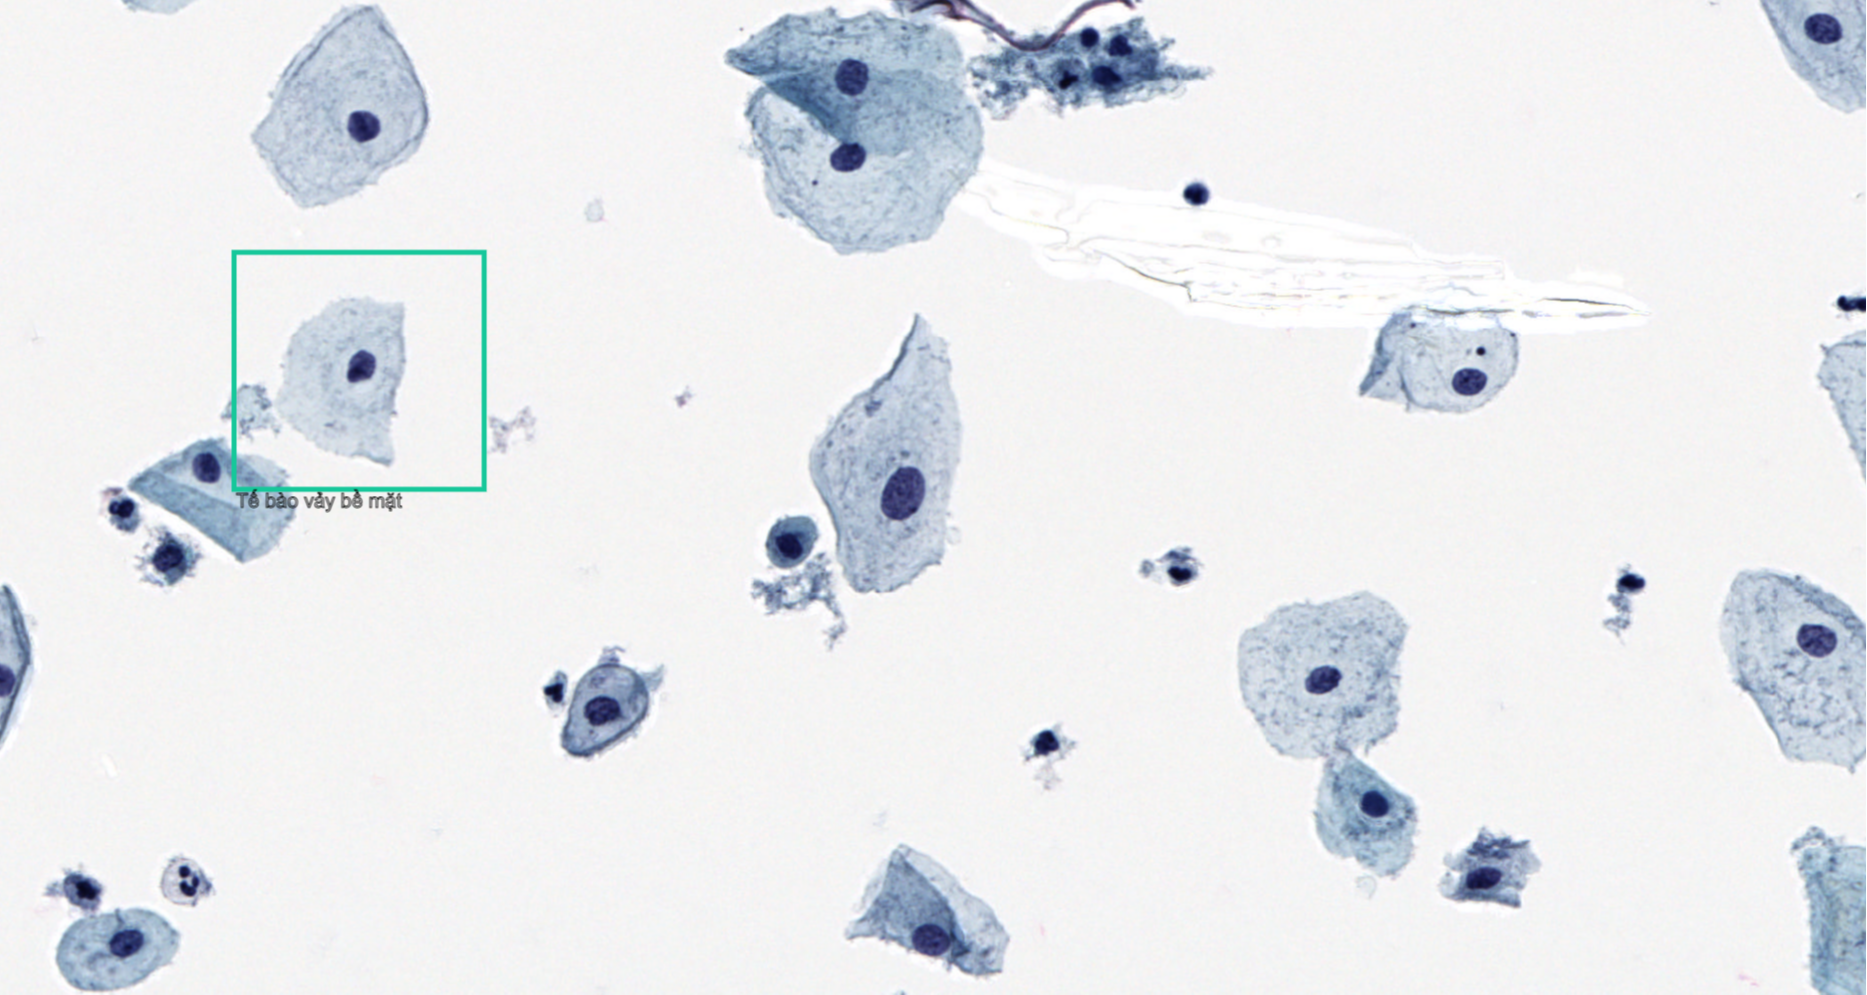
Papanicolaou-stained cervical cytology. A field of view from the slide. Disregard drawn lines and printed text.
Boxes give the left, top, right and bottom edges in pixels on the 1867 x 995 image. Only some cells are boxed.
Superficial squamous cell(s) at left=235, top=253, right=485, bottom=490
Superficial squamous cell(s) at left=1277, top=727, right=1489, bottom=920
Superficial squamous cell(s) at left=1292, top=727, right=1448, bottom=904